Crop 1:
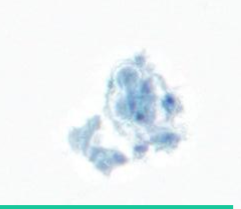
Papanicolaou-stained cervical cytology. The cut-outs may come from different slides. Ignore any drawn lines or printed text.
{"finding": "Trichomonas vaginalis", "category": "organism"}
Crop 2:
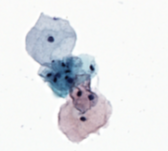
{"finding": "superficial squamous cell(s)", "category": "normal cellular component"}
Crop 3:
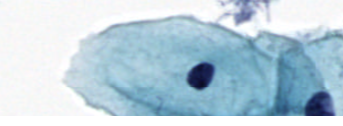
{"finding": "intermediate squamous cell(s)", "category": "normal cellular component"}